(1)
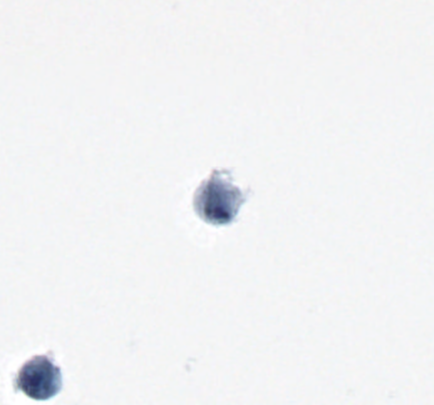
Cervical cytology, Papanicolaou stain.
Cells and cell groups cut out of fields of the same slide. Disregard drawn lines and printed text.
Finding: Trichomonas vaginalis
Category: organism
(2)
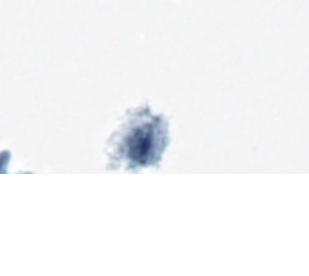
Finding: Trichomonas vaginalis
Category: organism
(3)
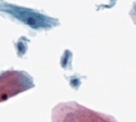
Finding: Trichomonas vaginalis
Category: organism
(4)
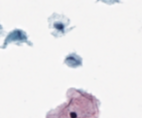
Finding: Trichomonas vaginalis
Category: organism
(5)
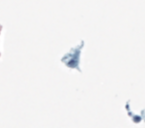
Finding: Trichomonas vaginalis
Category: organism
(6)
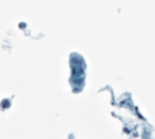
Finding: Trichomonas vaginalis
Category: organism